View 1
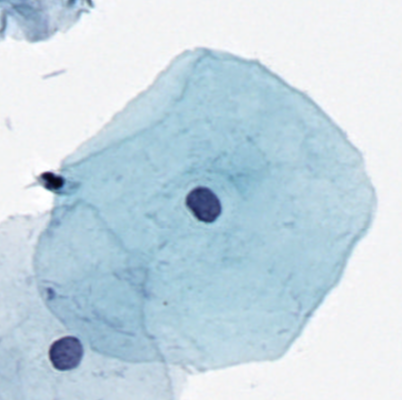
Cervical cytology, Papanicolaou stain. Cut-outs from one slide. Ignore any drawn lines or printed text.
Intermediate squamous cell(s).
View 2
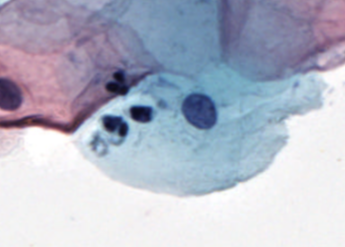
This shows intermediate squamous cell(s).
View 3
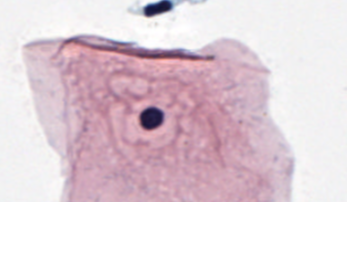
This shows superficial squamous cell(s).
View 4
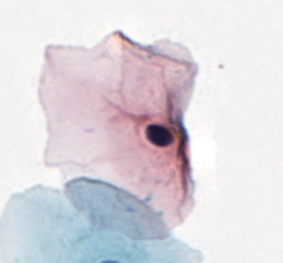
Interpretation: superficial squamous cell(s).
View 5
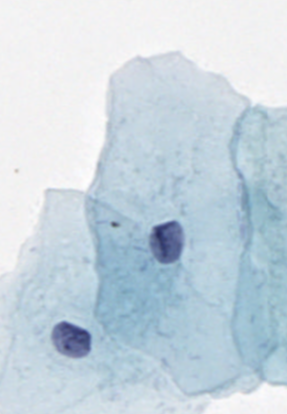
Seen here: intermediate squamous cell(s) (category: normal cellular component).
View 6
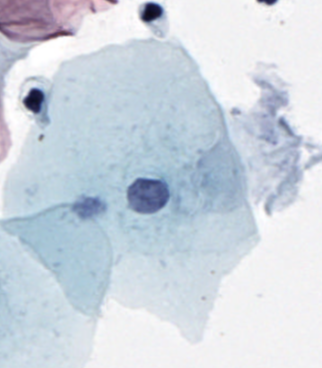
Intermediate squamous cell(s). Category: normal cellular component.
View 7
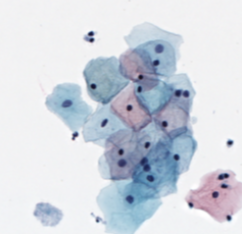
The finding here is superficial squamous cell(s).
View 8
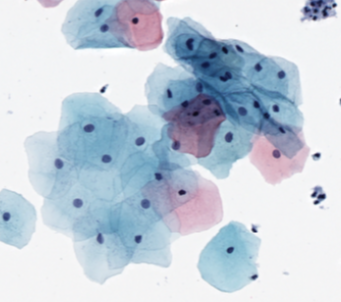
Seen here: intermediate squamous cell(s) (category: normal cellular component).